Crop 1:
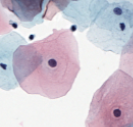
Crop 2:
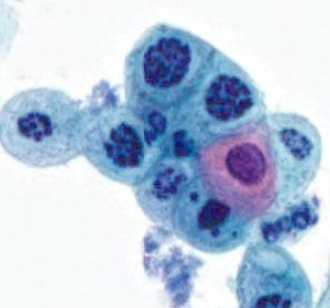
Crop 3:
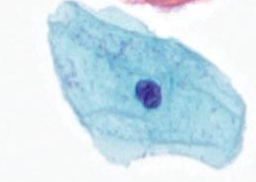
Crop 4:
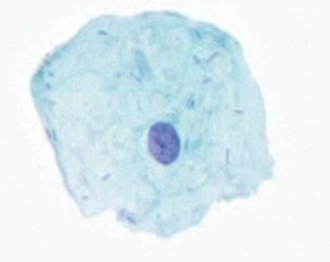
Cervical Pap test under the microscope.
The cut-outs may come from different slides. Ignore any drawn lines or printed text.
Crop 1: superficial squamous cell(s)
Crop 2: high-grade squamous intraepithelial lesion (HSIL)
Crop 3: intermediate squamous cell(s)
Crop 4: intermediate squamous cell(s)